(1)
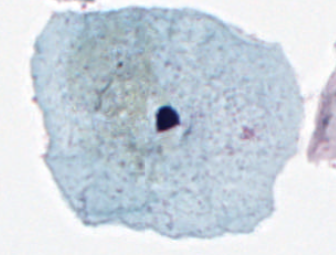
Cervical cytology, Papanicolaou stain.
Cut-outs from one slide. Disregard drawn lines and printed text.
{"finding": "superficial squamous cell(s)", "category": "normal cellular component"}
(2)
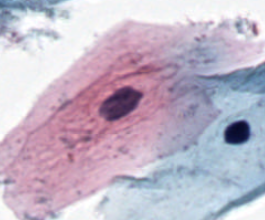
{"finding": "superficial squamous cell(s)", "category": "normal cellular component"}
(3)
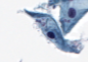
{"finding": "intermediate squamous cell(s)", "category": "normal cellular component"}
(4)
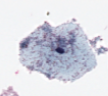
{"finding": "intermediate squamous cell(s)", "category": "normal cellular component"}
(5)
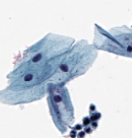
{"finding": "intermediate squamous cell(s)", "category": "normal cellular component"}
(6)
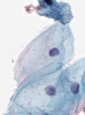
{"finding": "intermediate squamous cell(s)", "category": "normal cellular component"}